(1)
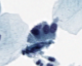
Pap test, light microscopy.
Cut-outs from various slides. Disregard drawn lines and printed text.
Seen here: endocervical cell(s) (category: normal cellular component).
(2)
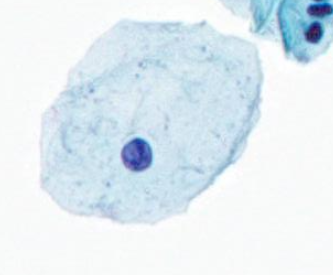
Intermediate squamous cell(s).
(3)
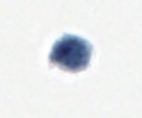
The finding here is Trichomonas vaginalis.